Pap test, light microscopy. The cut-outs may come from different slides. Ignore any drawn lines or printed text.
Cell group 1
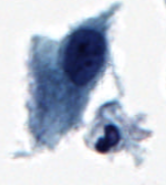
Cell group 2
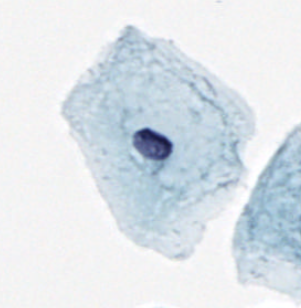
Cell group 1: squamous cell(s) with repair
Cell group 2: intermediate squamous cell(s)